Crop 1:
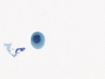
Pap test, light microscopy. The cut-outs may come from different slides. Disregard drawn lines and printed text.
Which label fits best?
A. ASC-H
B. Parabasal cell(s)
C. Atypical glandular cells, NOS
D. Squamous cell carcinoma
B. Parabasal cell(s)
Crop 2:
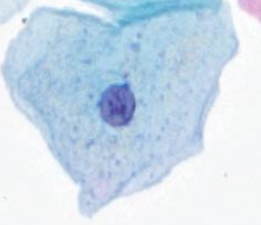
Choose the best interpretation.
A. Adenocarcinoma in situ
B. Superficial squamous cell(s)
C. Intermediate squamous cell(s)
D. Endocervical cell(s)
C. Intermediate squamous cell(s)